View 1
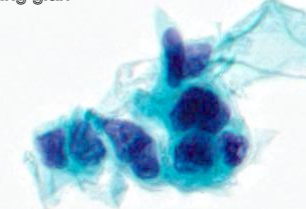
Pap test, light microscopy.
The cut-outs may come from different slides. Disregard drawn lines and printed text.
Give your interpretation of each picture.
HSIL.
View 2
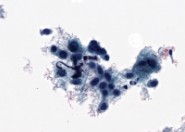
Read as squamous cell carcinoma.
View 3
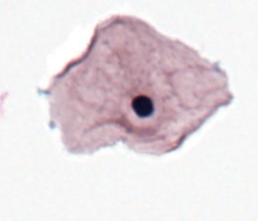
This shows superficial squamous cell(s).
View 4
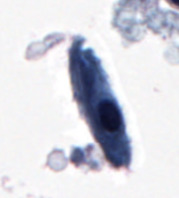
The finding here is squamous metaplasia.
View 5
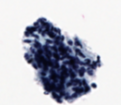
Interpretation: neutrophil(s).